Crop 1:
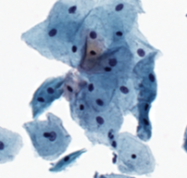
Cervical cytology, Papanicolaou stain.
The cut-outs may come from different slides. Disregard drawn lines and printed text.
Read as intermediate squamous cell(s).
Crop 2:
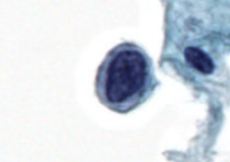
Interpretation: HSIL.
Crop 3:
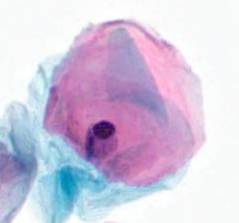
This shows superficial squamous cell(s).